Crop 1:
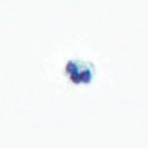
Cervical Pap test under the microscope.
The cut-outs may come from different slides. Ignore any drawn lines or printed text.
The finding here is neutrophil(s).
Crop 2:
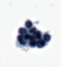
Interpretation: neutrophil(s).
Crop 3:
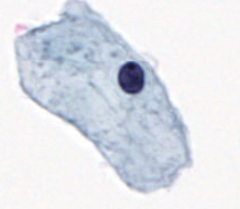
Intermediate squamous cell(s). Category: normal cellular component.
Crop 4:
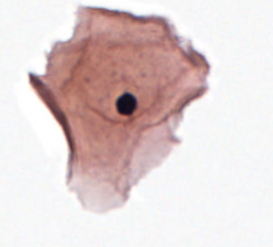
This shows superficial squamous cell(s).
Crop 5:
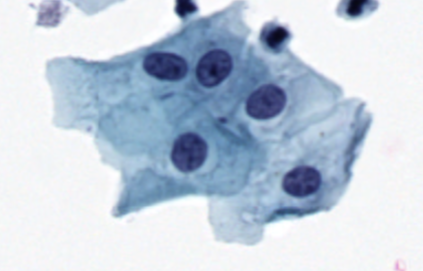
Intermediate squamous cell(s).